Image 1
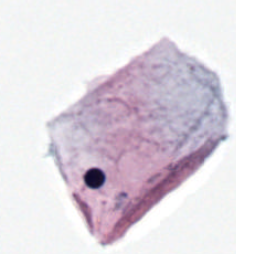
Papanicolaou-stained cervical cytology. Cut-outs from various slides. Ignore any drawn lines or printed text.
Superficial squamous cell(s). Category: normal cellular component.
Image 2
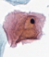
The finding here is superficial squamous cell(s).
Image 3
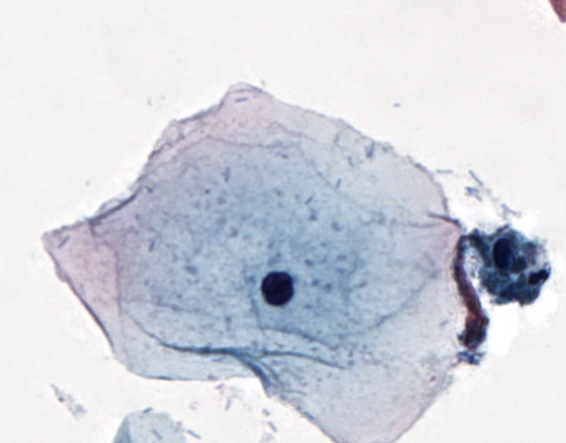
Read as intermediate squamous cell(s).